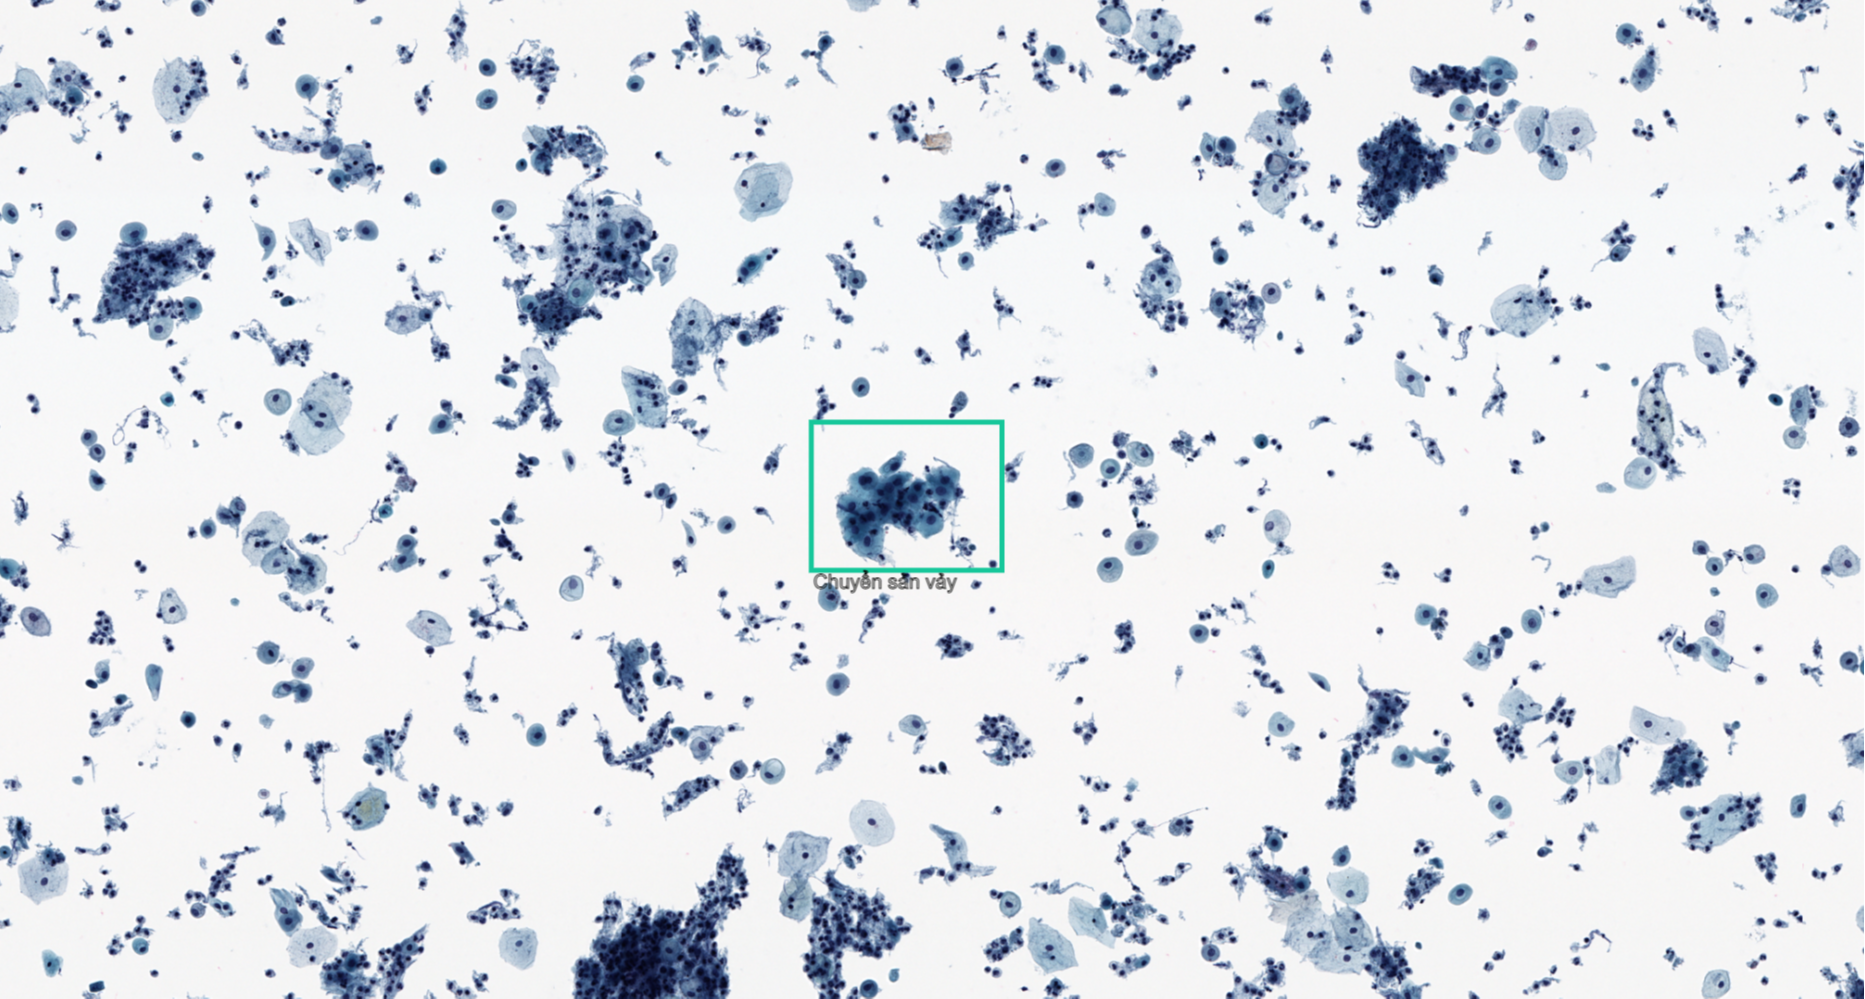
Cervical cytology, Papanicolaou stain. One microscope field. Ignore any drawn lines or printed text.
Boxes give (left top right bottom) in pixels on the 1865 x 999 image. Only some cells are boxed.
- (237 628 369 730): squamous metaplasia
- (440 63 523 134): squamous metaplasia
- (500 703 579 769): squamous metaplasia
- (812 423 1003 571): squamous metaplasia
- (1017 131 1086 207): squamous metaplasia
- (1072 500 1170 599): squamous metaplasia
- (1403 46 1549 153): squamous metaplasia